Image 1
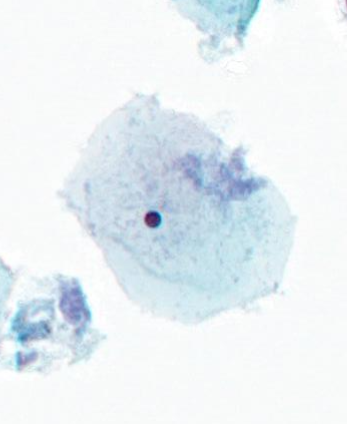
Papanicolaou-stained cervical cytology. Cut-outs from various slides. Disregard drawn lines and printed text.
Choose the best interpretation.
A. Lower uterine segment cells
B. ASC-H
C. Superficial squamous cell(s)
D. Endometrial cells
C. Superficial squamous cell(s)
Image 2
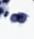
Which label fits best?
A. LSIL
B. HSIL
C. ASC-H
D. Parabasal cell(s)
B. HSIL
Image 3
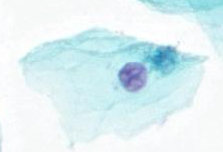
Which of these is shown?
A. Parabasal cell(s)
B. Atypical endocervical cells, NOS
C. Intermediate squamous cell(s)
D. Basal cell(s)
C. Intermediate squamous cell(s)